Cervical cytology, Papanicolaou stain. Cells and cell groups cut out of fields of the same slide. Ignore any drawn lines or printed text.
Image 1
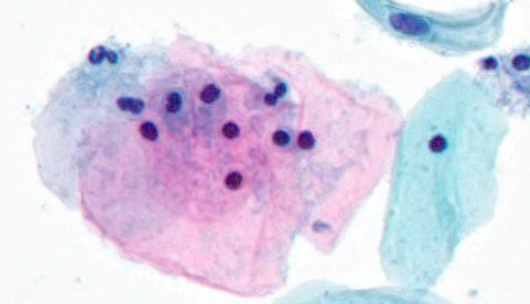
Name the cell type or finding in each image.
This shows superficial squamous cell(s).
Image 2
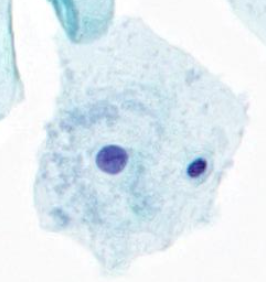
Intermediate squamous cell(s). Category: normal cellular component.
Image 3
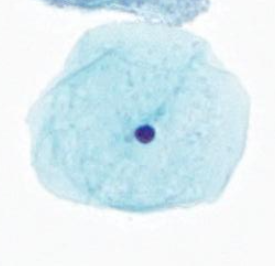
This shows superficial squamous cell(s).
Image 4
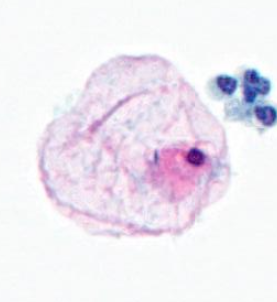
The finding here is superficial squamous cell(s).
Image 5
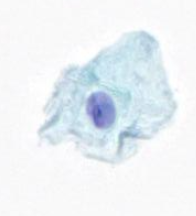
Seen here: intermediate squamous cell(s) (category: normal cellular component).